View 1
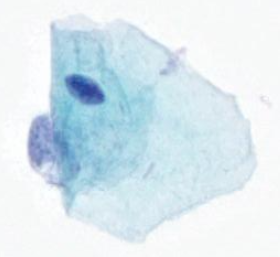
Cervical cytology, Papanicolaou stain.
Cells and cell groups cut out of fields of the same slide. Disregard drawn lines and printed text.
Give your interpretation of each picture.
Read as superficial squamous cell(s).
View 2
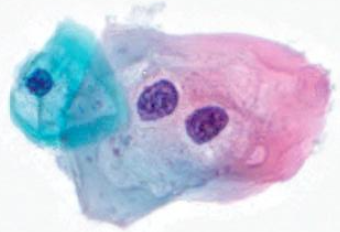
The finding here is ASC-US.
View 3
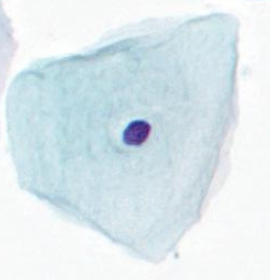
Superficial squamous cell(s). Category: normal cellular component.
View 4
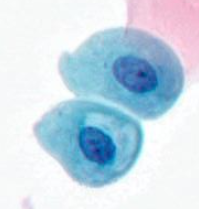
Interpretation: squamous metaplasia.
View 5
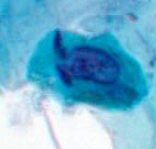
Interpretation: ASC-US.
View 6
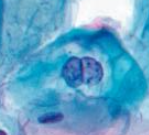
Read as cell(s) infected with herpes simplex virus (HSV).